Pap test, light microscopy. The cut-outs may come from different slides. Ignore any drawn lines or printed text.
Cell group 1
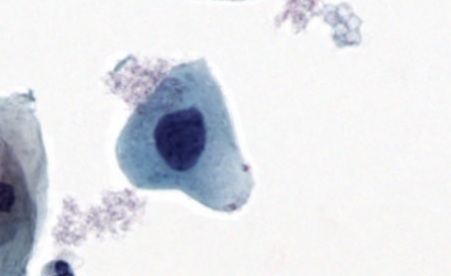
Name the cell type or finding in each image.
Low-grade squamous intraepithelial lesion (LSIL). Category: epithelial cell abnormality, squamous.
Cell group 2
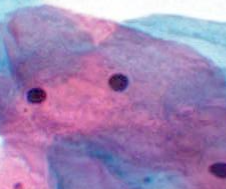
Read as superficial squamous cell(s).
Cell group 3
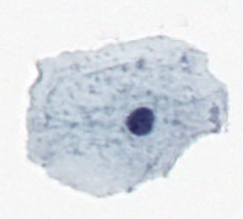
Interpretation: intermediate squamous cell(s).
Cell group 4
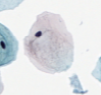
Superficial squamous cell(s).
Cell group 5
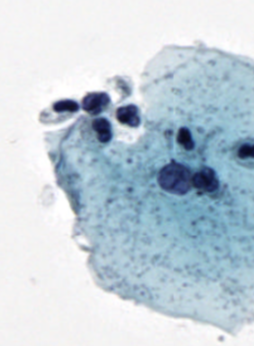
Superficial squamous cell(s). Category: normal cellular component.
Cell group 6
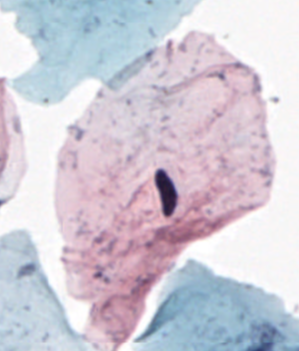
Read as superficial squamous cell(s).